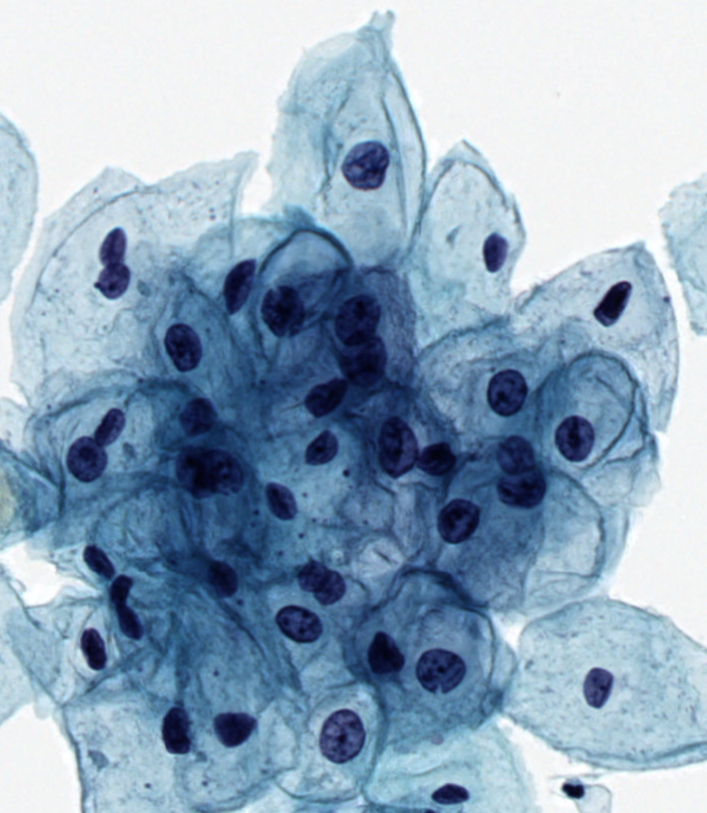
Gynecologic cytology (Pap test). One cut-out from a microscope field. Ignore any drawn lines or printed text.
{"finding": "ASC-US", "category": "epithelial cell abnormality, squamous"}